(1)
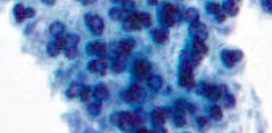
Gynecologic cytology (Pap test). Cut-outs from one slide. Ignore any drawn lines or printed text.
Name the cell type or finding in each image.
Neutrophil(s).
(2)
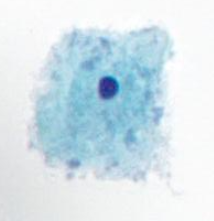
This shows superficial squamous cell(s).
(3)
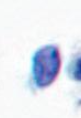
Read as histiocyte(s).
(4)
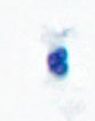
This shows neutrophil(s).
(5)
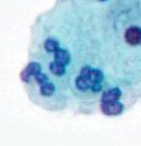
Interpretation: neutrophil(s).